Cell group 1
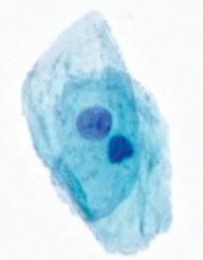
Pap test, light microscopy.
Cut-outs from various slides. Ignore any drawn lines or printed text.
Finding: intermediate squamous cell(s)
Category: normal cellular component
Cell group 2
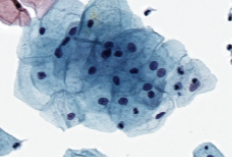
Finding: intermediate squamous cell(s)
Category: normal cellular component
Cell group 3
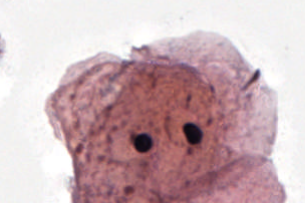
Finding: superficial squamous cell(s)
Category: normal cellular component
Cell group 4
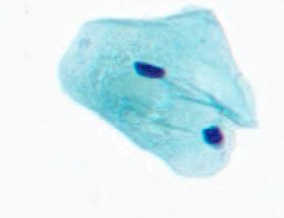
Finding: superficial squamous cell(s)
Category: normal cellular component
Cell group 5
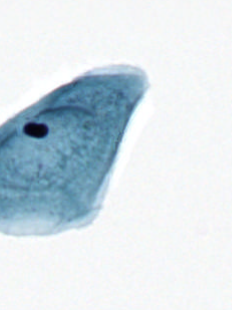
Finding: superficial squamous cell(s)
Category: normal cellular component